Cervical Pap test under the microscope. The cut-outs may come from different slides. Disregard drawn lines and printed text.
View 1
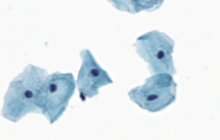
Finding: intermediate squamous cell(s)
Category: normal cellular component
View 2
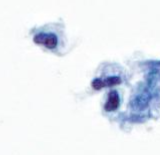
Finding: neutrophil(s)
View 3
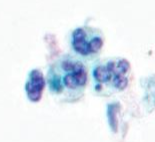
Finding: neutrophil(s)
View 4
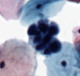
Finding: adenocarcinoma in situ (AIS)
Category: epithelial cell abnormality, glandular
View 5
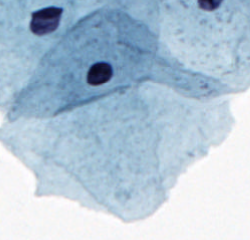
Finding: intermediate squamous cell(s)
Category: normal cellular component